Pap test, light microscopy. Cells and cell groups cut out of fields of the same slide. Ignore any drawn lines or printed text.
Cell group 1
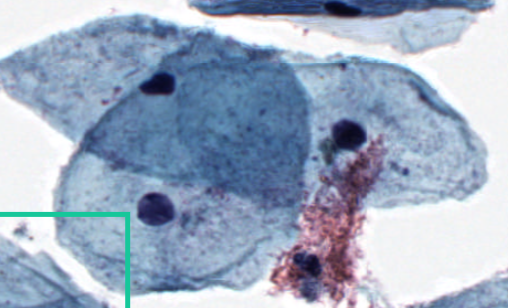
Finding: intermediate squamous cell(s)
Category: normal cellular component
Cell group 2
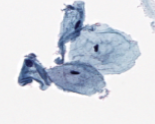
Finding: intermediate squamous cell(s)
Category: normal cellular component
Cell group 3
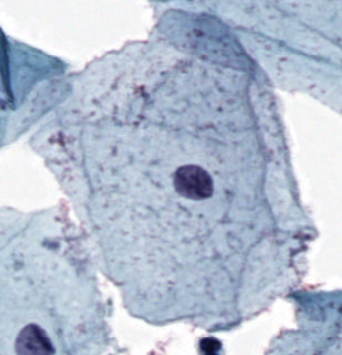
Finding: intermediate squamous cell(s)
Category: normal cellular component
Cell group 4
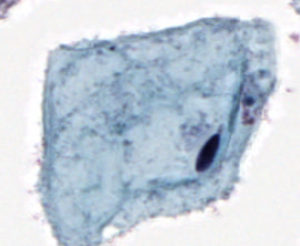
Finding: superficial squamous cell(s)
Category: normal cellular component
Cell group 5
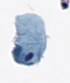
Finding: intermediate squamous cell(s)
Category: normal cellular component
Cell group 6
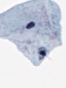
Finding: intermediate squamous cell(s)
Category: normal cellular component